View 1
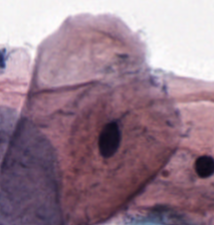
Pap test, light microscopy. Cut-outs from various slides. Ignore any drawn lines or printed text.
Finding: superficial squamous cell(s)
Category: normal cellular component
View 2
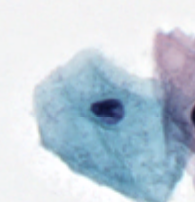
Finding: intermediate squamous cell(s)
Category: normal cellular component
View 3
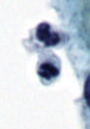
Finding: neutrophil(s)
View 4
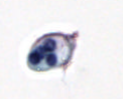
Finding: neutrophil(s)
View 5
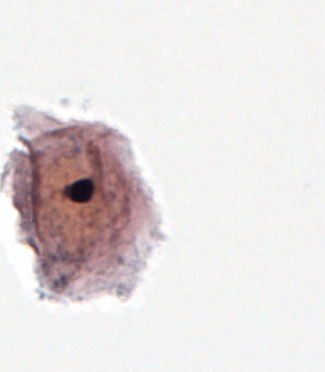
Finding: superficial squamous cell(s)
Category: normal cellular component
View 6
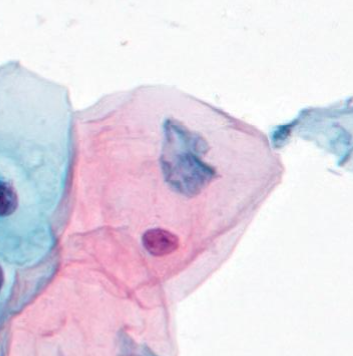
Finding: superficial squamous cell(s)
Category: normal cellular component
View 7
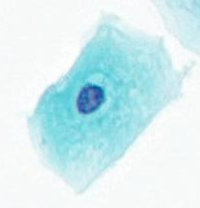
Finding: intermediate squamous cell(s)
Category: normal cellular component
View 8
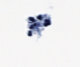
Finding: neutrophil(s)